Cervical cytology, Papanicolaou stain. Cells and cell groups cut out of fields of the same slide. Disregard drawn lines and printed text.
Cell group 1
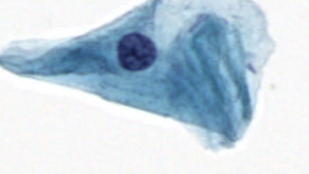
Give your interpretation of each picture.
Read as ASC-US.
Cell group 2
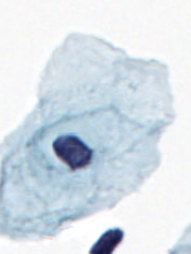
Seen here: intermediate squamous cell(s) (category: normal cellular component).
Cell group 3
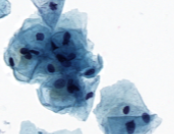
Intermediate squamous cell(s).
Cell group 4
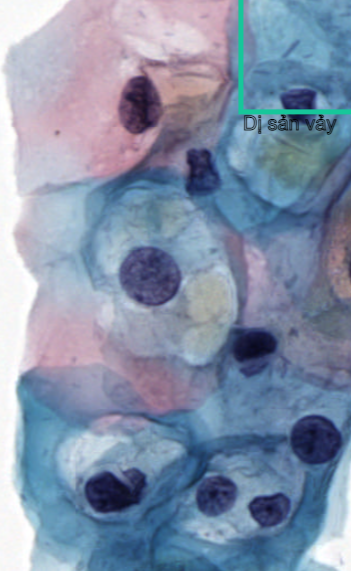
Interpretation: LSIL.
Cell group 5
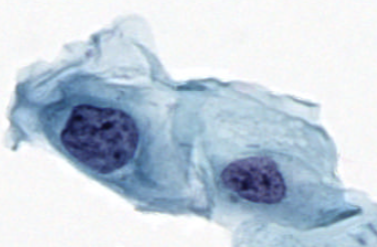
This shows LSIL.
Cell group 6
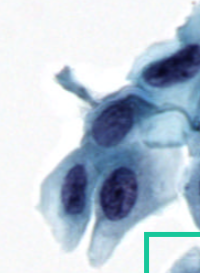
Interpretation: LSIL.